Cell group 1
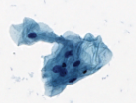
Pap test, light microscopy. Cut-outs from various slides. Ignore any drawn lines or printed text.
Finding: squamous metaplasia
Category: non-neoplastic finding
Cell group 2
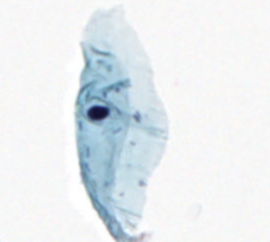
Finding: superficial squamous cell(s)
Category: normal cellular component
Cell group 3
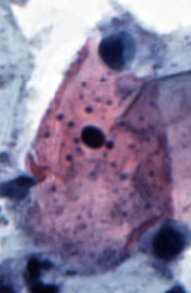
Finding: superficial squamous cell(s)
Category: normal cellular component
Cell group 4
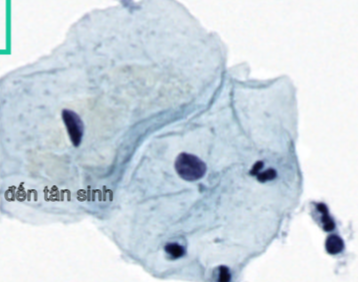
Finding: intermediate squamous cell(s)
Category: normal cellular component
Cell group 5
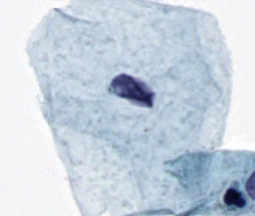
Finding: intermediate squamous cell(s)
Category: normal cellular component
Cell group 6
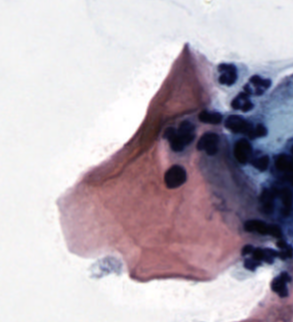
Finding: superficial squamous cell(s)
Category: normal cellular component